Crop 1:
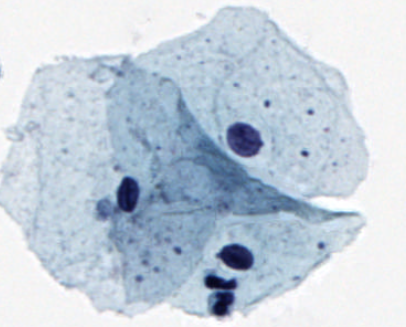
Pap test, light microscopy.
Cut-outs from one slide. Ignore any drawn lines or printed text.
Read as intermediate squamous cell(s).
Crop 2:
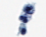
Polymorphonuclear neutrophil(s).
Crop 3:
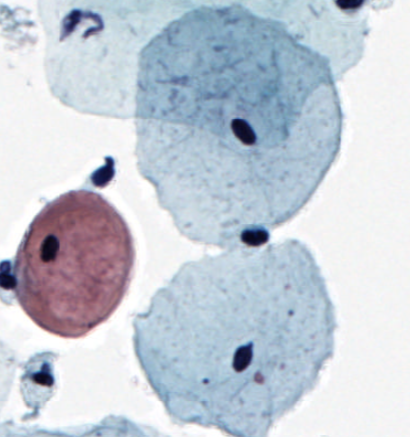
Interpretation: superficial squamous cell(s).
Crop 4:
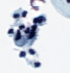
Polymorphonuclear neutrophil(s).
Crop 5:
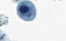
Seen here: parabasal cell(s) (category: normal cellular component).
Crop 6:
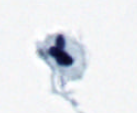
The finding here is polymorphonuclear neutrophil(s).